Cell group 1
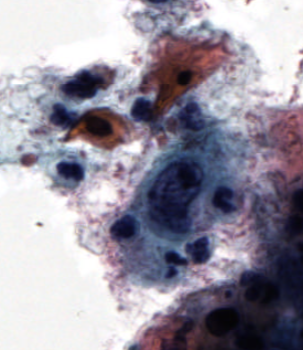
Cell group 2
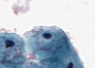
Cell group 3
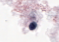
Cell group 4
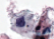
Cervical cytology, Papanicolaou stain.
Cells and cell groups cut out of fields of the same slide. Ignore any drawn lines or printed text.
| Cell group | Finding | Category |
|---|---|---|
| 1 | squamous cell carcinoma | epithelial cell abnormality, squamous |
| 2 | intermediate squamous cell(s) | normal cellular component |
| 3 | neutrophil(s) | - |
| 4 | atypical squamous cells, cannot exclude HSIL (ASC-H) | epithelial cell abnormality, squamous |